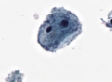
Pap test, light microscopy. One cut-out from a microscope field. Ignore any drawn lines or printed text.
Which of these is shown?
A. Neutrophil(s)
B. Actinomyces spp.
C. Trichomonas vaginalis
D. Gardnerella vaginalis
D. Gardnerella vaginalis